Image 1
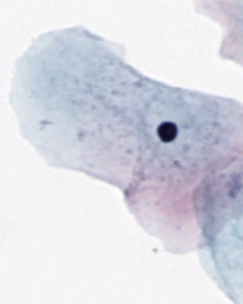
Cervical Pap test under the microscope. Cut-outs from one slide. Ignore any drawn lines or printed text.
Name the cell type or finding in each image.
Interpretation: superficial squamous cell(s).
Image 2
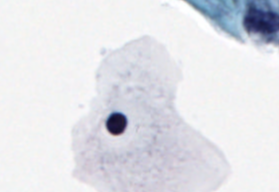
Read as superficial squamous cell(s).
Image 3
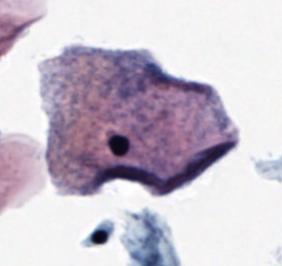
This shows superficial squamous cell(s).
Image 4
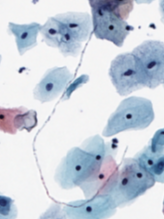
Fungal organisms morphologically consistent with Candida spp. Category: organism.
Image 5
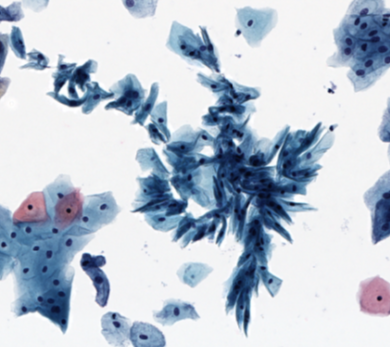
This shows fungal organisms morphologically consistent with Candida spp.
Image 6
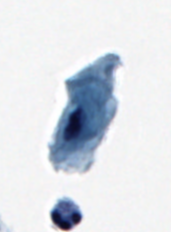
The finding here is superficial squamous cell(s).